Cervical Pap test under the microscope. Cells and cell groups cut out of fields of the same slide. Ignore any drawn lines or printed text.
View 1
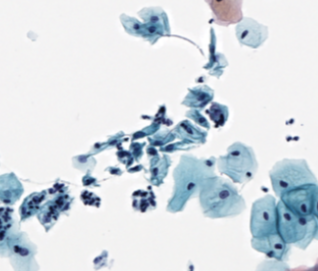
{"finding": "Candida spp.", "category": "organism"}
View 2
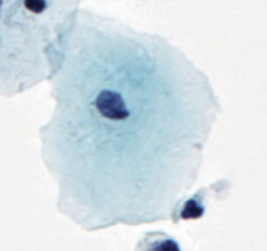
{"finding": "superficial squamous cell(s)", "category": "normal cellular component"}
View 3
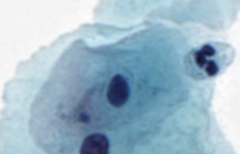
{"finding": "superficial squamous cell(s)", "category": "normal cellular component"}
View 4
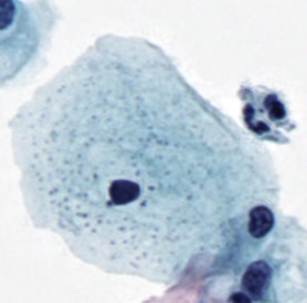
{"finding": "superficial squamous cell(s)", "category": "normal cellular component"}
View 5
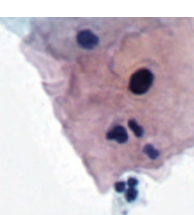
{"finding": "superficial squamous cell(s)", "category": "normal cellular component"}